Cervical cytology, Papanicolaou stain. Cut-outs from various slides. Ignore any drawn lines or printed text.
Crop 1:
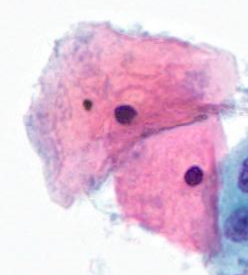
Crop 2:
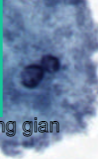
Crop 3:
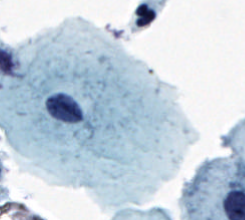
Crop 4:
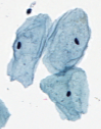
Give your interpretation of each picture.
Crop 1: superficial squamous cell(s)
Crop 2: superficial squamous cell(s)
Crop 3: superficial squamous cell(s)
Crop 4: superficial squamous cell(s)